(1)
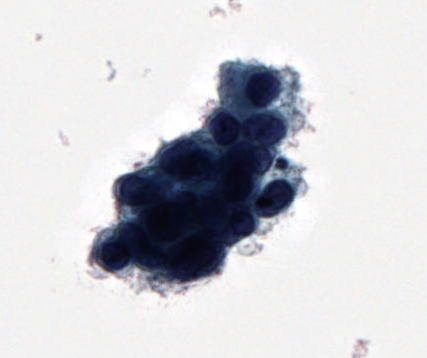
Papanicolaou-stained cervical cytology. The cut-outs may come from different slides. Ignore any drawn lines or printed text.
The finding here is atypical glandular cells, not otherwise specified (AGC-NOS).
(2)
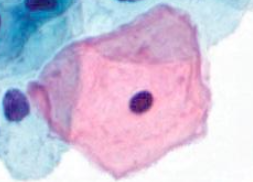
The finding here is superficial squamous cell(s).
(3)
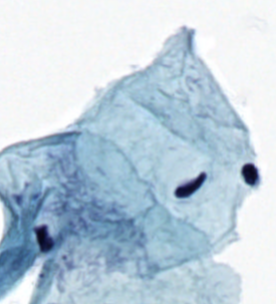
Seen here: superficial squamous cell(s) (category: normal cellular component).
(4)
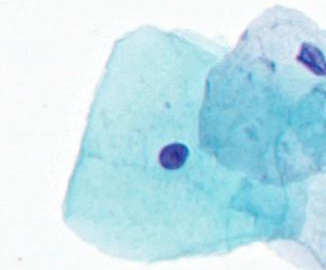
Read as intermediate squamous cell(s).
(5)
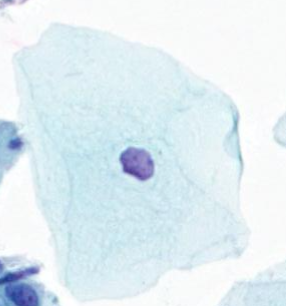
Intermediate squamous cell(s). Category: normal cellular component.